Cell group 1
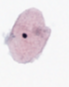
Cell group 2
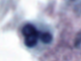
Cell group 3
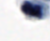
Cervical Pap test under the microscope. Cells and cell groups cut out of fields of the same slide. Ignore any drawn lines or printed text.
Cell group 1: superficial squamous cell(s)
Cell group 2: neutrophil(s)
Cell group 3: neutrophil(s)